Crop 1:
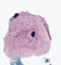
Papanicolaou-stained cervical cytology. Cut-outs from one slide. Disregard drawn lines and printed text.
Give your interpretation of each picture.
Superficial squamous cell(s). Category: normal cellular component.
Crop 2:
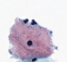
Superficial squamous cell(s). Category: normal cellular component.
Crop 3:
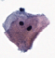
Superficial squamous cell(s).
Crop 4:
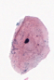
Superficial squamous cell(s).
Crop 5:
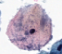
Superficial squamous cell(s). Category: normal cellular component.